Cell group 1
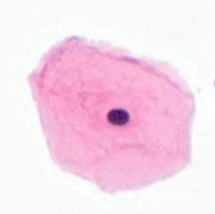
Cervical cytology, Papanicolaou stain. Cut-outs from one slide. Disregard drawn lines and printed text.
The finding here is superficial squamous cell(s).
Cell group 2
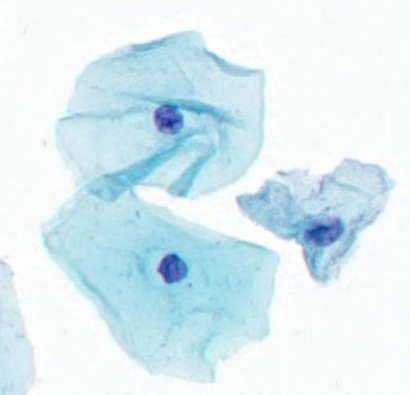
Seen here: intermediate squamous cell(s) (category: normal cellular component).
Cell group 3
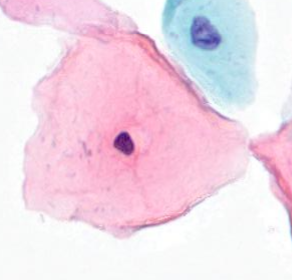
Superficial squamous cell(s).